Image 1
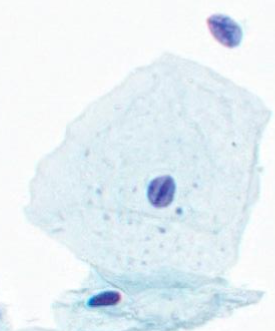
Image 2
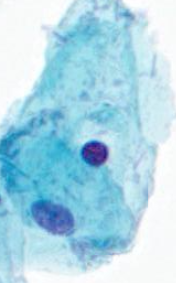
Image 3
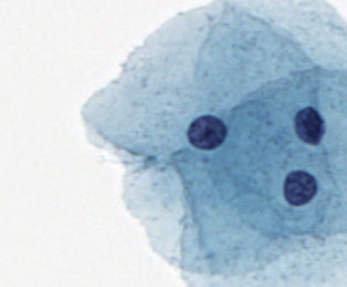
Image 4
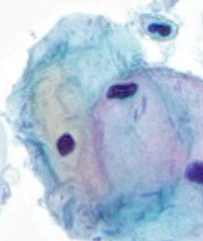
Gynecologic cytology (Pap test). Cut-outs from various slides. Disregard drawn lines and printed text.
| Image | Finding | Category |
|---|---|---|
| 1 | intermediate squamous cell(s) | normal cellular component |
| 2 | superficial squamous cell(s) | normal cellular component |
| 3 | intermediate squamous cell(s) | normal cellular component |
| 4 | superficial squamous cell(s) | normal cellular component |